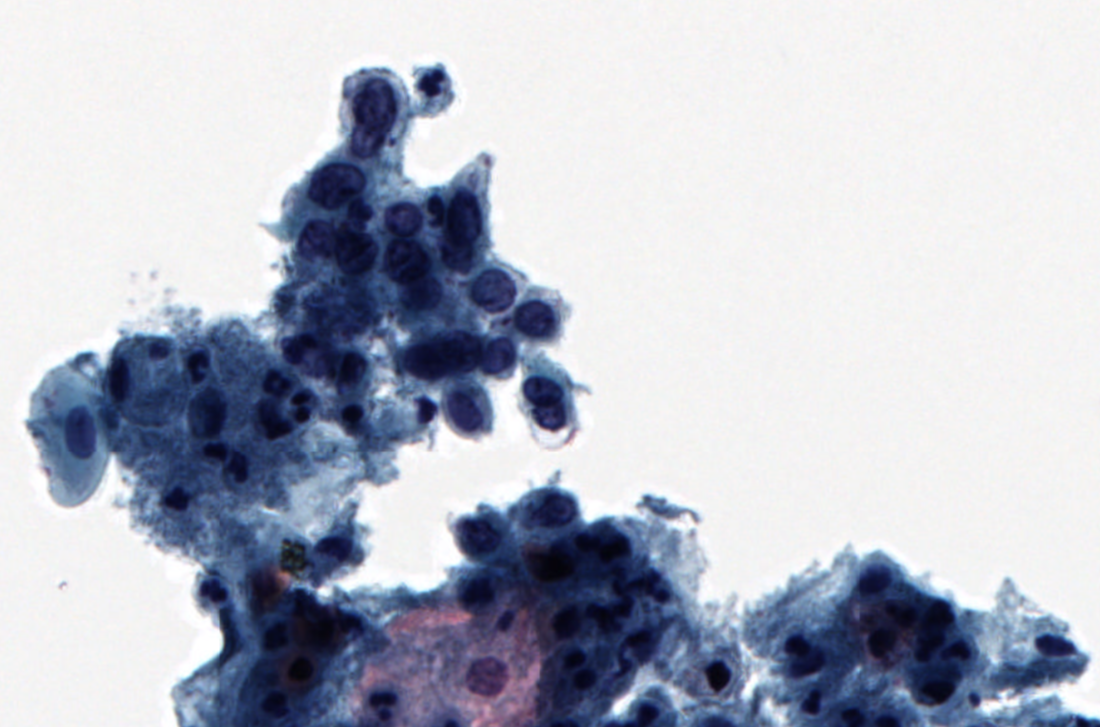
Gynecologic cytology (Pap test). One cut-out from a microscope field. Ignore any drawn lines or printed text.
Finding: HSIL
Category: epithelial cell abnormality, squamous